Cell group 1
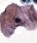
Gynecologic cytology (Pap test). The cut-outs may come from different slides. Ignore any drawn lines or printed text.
Superficial squamous cell(s). Category: normal cellular component.
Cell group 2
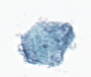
Interpretation: shift in flora suggestive of bacterial vaginosis.
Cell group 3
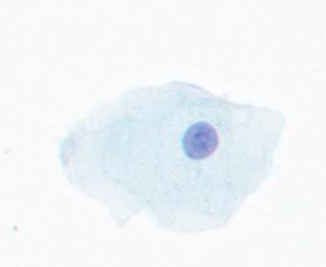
Intermediate squamous cell(s).
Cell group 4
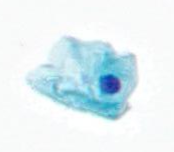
Intermediate squamous cell(s).
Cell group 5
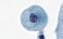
Interpretation: parabasal cell(s).